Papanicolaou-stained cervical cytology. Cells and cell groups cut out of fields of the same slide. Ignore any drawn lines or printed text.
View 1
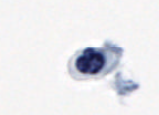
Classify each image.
Polymorphonuclear neutrophil(s).
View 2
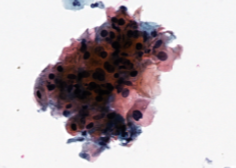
ASC-US.
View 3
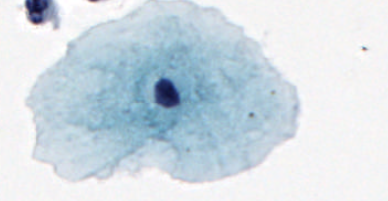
Seen here: intermediate squamous cell(s) (category: normal cellular component).
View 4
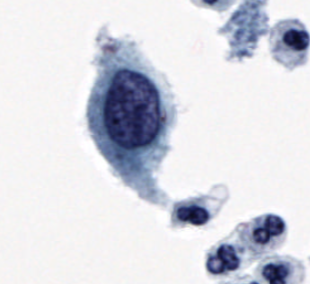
Read as ASC-H.